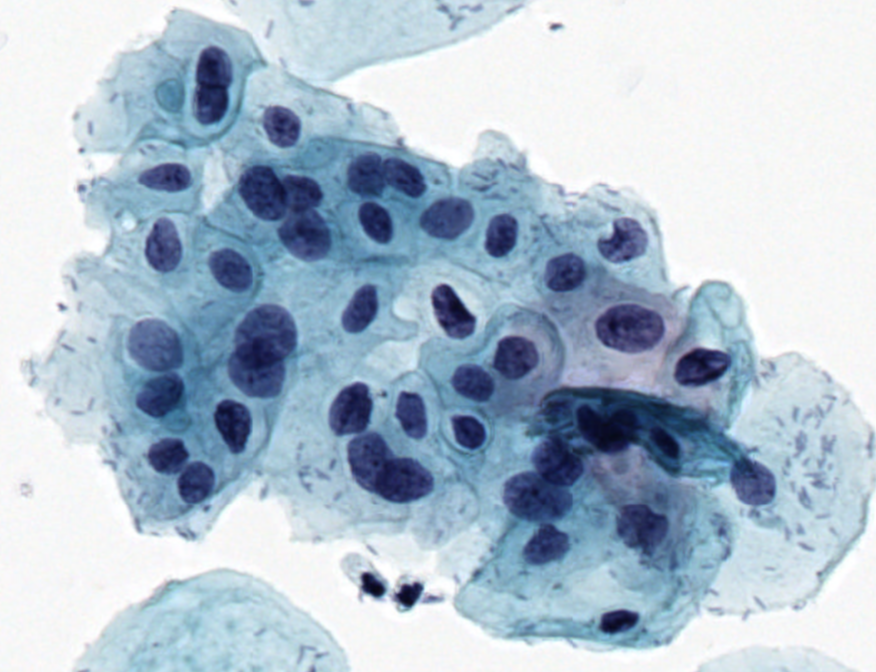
Cervical cytology, Papanicolaou stain.
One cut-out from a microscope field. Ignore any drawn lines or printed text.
{"finding": "LSIL", "category": "epithelial cell abnormality, squamous"}